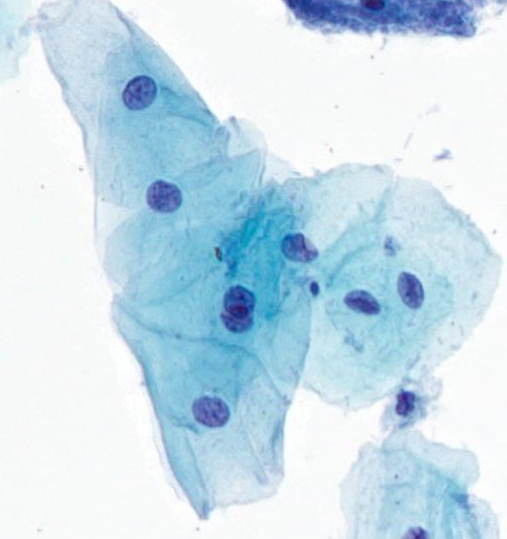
Gynecologic cytology (Pap test).
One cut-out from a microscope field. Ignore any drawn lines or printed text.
{"finding": "intermediate squamous cell(s)", "category": "normal cellular component"}